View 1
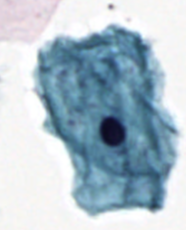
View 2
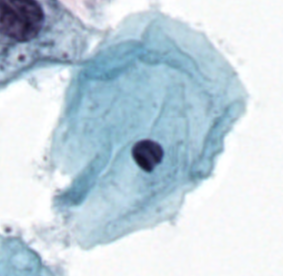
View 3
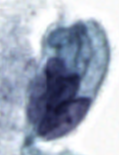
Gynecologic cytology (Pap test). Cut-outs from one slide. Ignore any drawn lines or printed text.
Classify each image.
View 1: superficial squamous cell(s)
View 2: superficial squamous cell(s)
View 3: endocervical glandular cell(s)